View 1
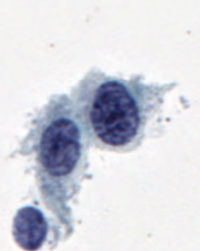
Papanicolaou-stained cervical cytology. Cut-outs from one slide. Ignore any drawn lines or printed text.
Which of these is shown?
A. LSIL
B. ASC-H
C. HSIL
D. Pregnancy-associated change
C. HSIL
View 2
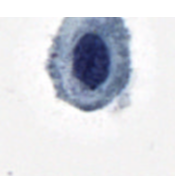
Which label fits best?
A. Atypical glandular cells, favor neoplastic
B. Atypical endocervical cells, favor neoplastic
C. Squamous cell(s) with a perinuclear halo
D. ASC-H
D. ASC-H